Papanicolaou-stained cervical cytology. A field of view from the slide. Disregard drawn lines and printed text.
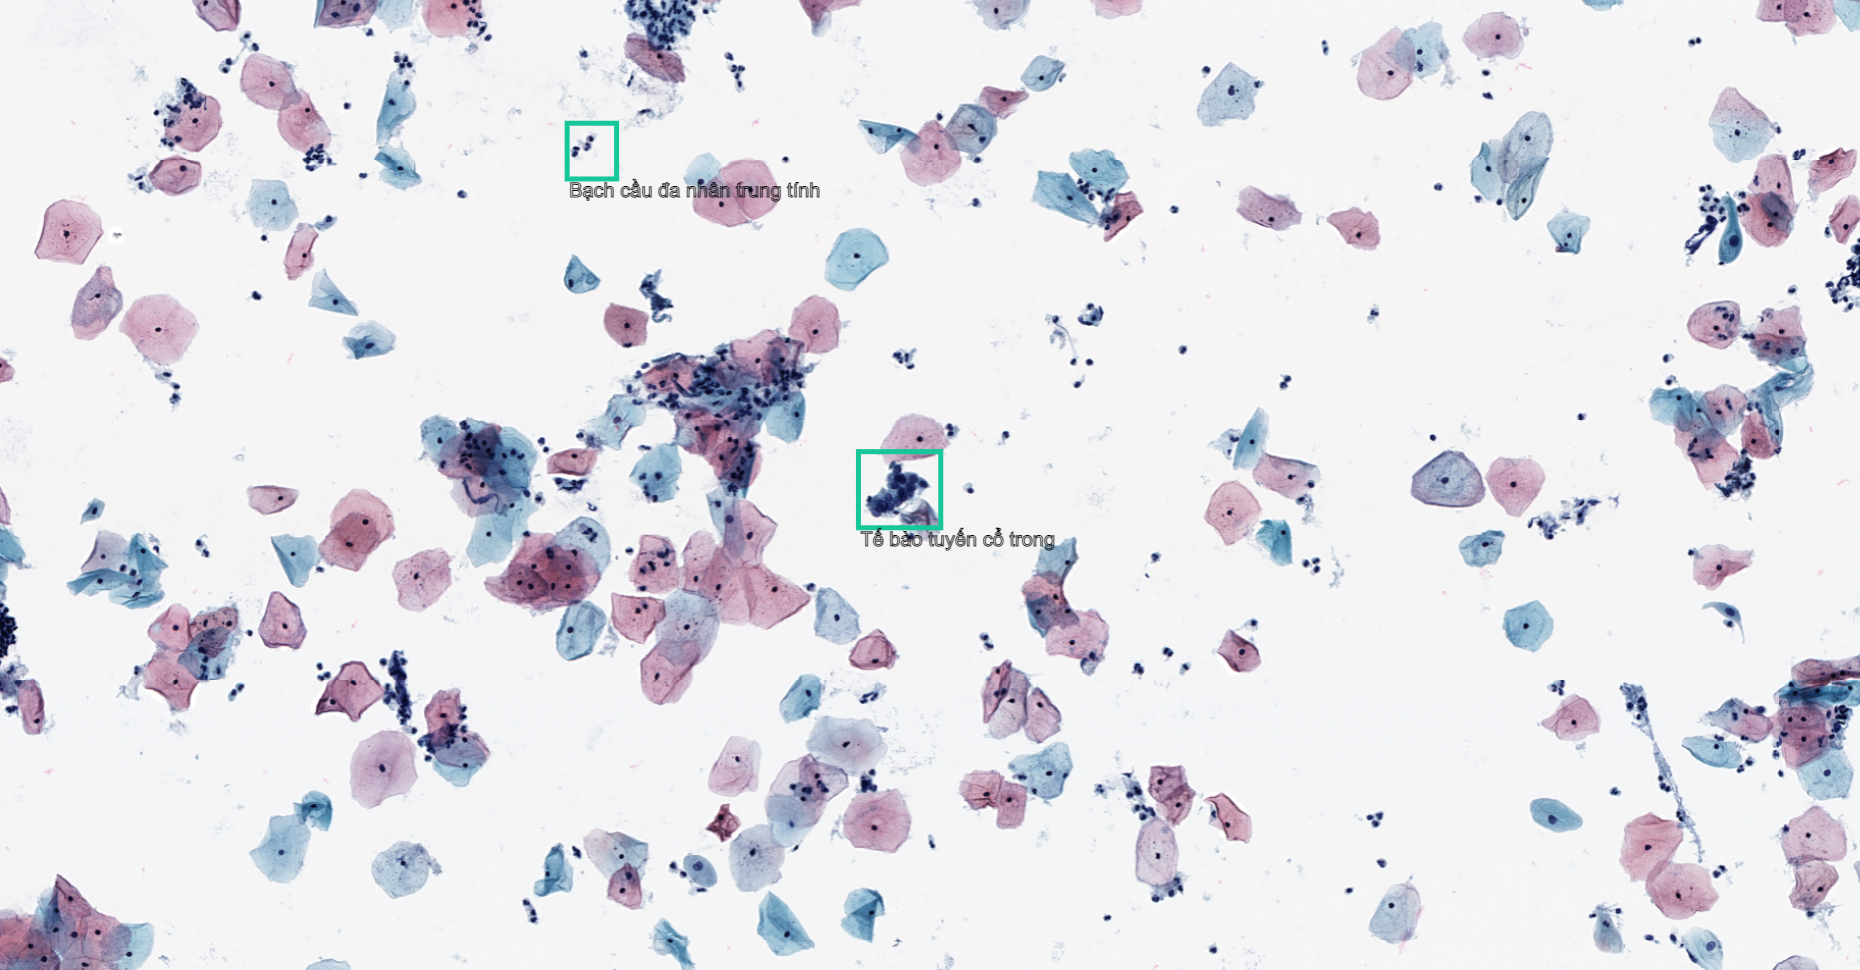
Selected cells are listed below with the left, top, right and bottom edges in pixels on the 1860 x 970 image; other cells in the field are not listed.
- left=284, top=136, right=336, bottom=187: neutrophil(s)
- left=385, top=51, right=435, bottom=95: neutrophil(s)
- left=404, top=678, right=482, bottom=773: neutrophil(s)
- left=567, top=123, right=617, bottom=179: neutrophil(s)
- left=858, top=452, right=941, bottom=528: endocervical glandular cell(s)
- left=865, top=324, right=931, bottom=388: neutrophil(s)
- left=1128, top=630, right=1215, bottom=696: neutrophil(s)
- left=1263, top=351, right=1313, bottom=410: neutrophil(s)
- left=1287, top=541, right=1346, bottom=608: neutrophil(s)
- left=1350, top=790, right=1404, bottom=852: neutrophil(s)
- left=1557, top=380, right=1615, bottom=443: neutrophil(s)
- left=1700, top=836, right=1742, bottom=899: neutrophil(s)